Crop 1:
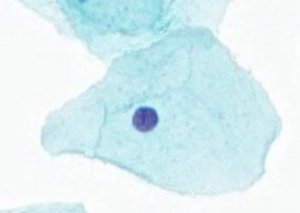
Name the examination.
Gynecologic cytology (Pap test).
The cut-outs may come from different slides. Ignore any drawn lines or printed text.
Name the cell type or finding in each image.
Seen here: intermediate squamous cell(s) (category: normal cellular component).
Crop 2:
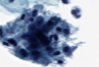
Polymorphonuclear neutrophil(s).
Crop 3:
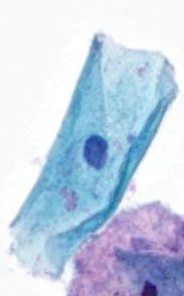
Intermediate squamous cell(s).
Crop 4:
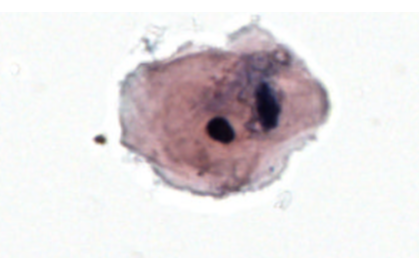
The finding here is superficial squamous cell(s).
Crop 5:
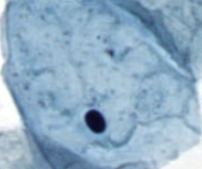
Interpretation: superficial squamous cell(s).